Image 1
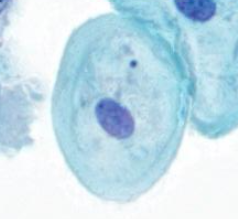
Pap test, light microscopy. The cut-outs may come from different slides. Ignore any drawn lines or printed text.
The finding here is intermediate squamous cell(s).
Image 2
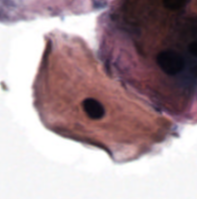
Superficial squamous cell(s). Category: normal cellular component.
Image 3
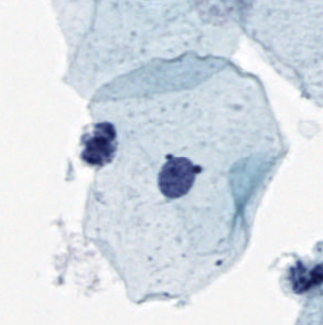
This shows intermediate squamous cell(s).
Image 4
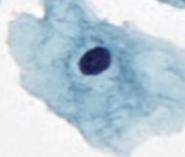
This shows superficial squamous cell(s).
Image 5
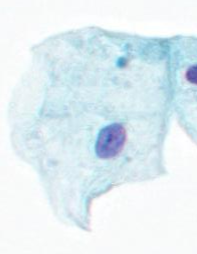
Intermediate squamous cell(s).
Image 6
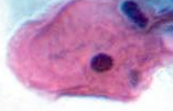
Superficial squamous cell(s).